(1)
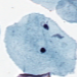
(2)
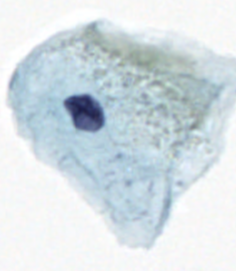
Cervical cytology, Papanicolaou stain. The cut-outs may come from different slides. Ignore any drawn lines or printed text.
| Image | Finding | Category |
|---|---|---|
| 1 | superficial squamous cell(s) | normal cellular component |
| 2 | intermediate squamous cell(s) | normal cellular component |